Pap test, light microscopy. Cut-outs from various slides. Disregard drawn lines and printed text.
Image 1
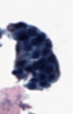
{"finding": "endocervical cell(s)", "category": "normal cellular component"}
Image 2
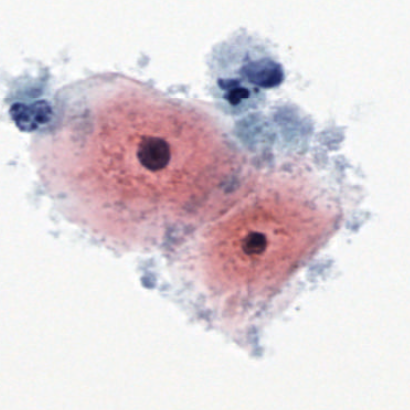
{"finding": "Gardnerella vaginalis", "category": "organism"}
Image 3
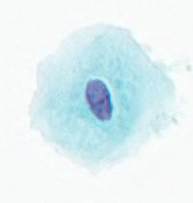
{"finding": "intermediate squamous cell(s)", "category": "normal cellular component"}
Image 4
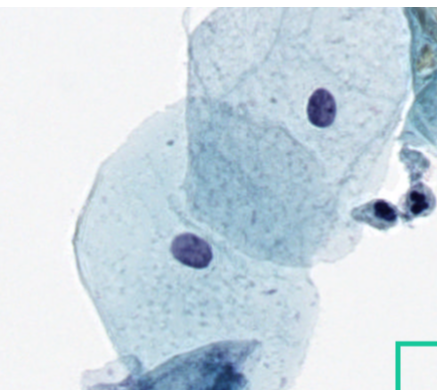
{"finding": "intermediate squamous cell(s)", "category": "normal cellular component"}
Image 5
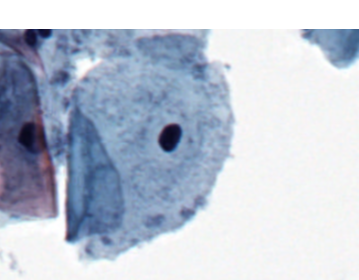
{"finding": "superficial squamous cell(s)", "category": "normal cellular component"}
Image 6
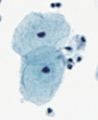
{"finding": "superficial squamous cell(s)", "category": "normal cellular component"}
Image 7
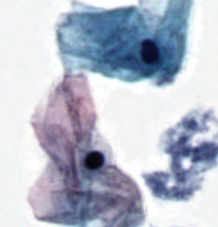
{"finding": "superficial squamous cell(s)", "category": "normal cellular component"}
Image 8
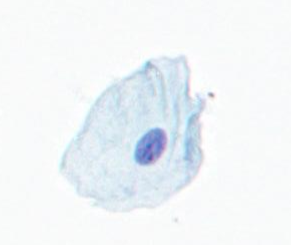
{"finding": "intermediate squamous cell(s)", "category": "normal cellular component"}